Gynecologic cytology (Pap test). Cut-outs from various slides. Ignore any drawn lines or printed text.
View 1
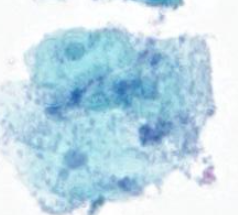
{"finding": "Gardnerella vaginalis", "category": "organism"}
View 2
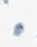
{"finding": "Trichomonas vaginalis", "category": "organism"}
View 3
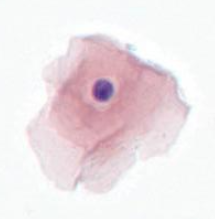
{"finding": "superficial squamous cell(s)", "category": "normal cellular component"}
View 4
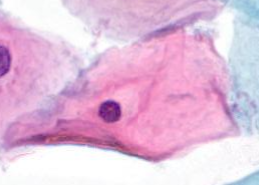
{"finding": "superficial squamous cell(s)", "category": "normal cellular component"}
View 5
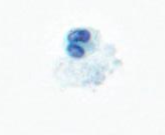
{"finding": "neutrophil(s)"}
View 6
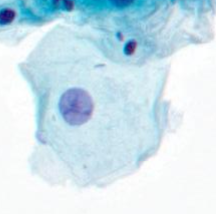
{"finding": "intermediate squamous cell(s)", "category": "normal cellular component"}